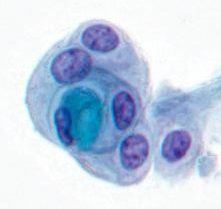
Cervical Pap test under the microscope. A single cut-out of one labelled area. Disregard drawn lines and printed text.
Finding: ASC-H
Category: epithelial cell abnormality, squamous